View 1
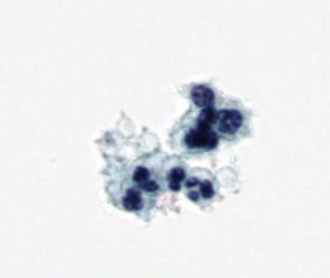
Pap test, light microscopy.
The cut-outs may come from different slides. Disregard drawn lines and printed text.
Interpretation: neutrophil(s).
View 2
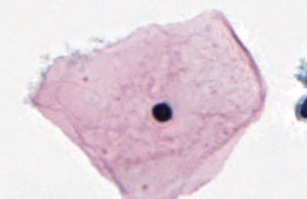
Superficial squamous cell(s).
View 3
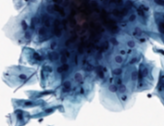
The finding here is fungal organisms morphologically consistent with Candida spp.
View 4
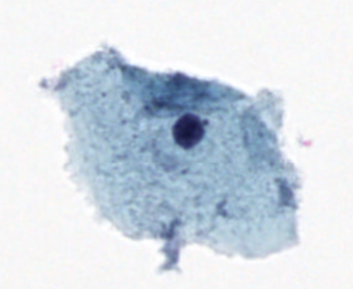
The finding here is superficial squamous cell(s).